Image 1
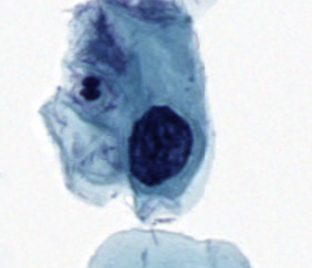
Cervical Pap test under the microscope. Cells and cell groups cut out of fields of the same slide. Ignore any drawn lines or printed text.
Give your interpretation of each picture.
LSIL.
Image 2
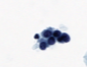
Seen here: ASC-H (category: epithelial cell abnormality, squamous).
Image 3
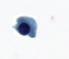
ASC-H.
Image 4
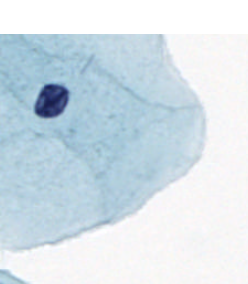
Interpretation: intermediate squamous cell(s).
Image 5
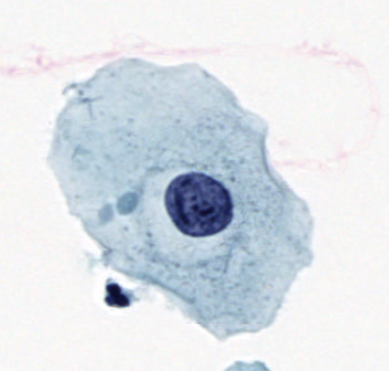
Atypical squamous cells of undetermined significance (ASC-US).